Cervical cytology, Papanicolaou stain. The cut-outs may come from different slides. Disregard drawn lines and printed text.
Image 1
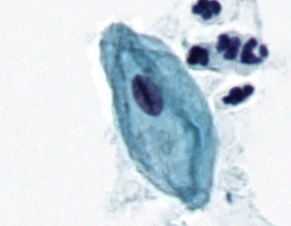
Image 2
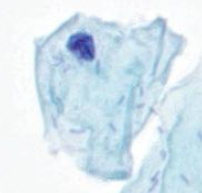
Image 1: intermediate squamous cell(s)
Image 2: intermediate squamous cell(s)